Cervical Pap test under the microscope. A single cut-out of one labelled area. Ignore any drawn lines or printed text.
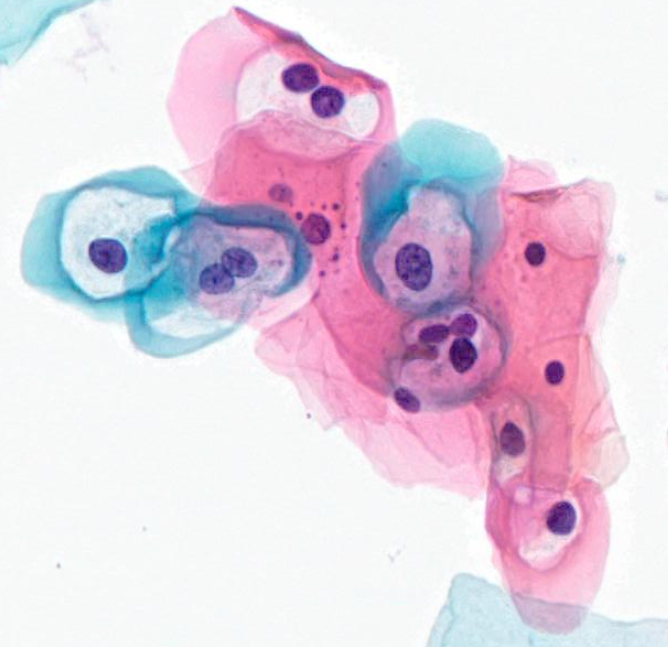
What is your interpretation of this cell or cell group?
The finding here is low-grade squamous intraepithelial lesion (LSIL).